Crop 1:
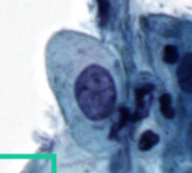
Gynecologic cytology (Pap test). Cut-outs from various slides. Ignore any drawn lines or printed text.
Seen here: ASC-H (category: epithelial cell abnormality, squamous).
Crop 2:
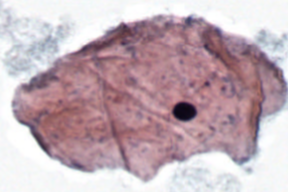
Seen here: superficial squamous cell(s) (category: normal cellular component).